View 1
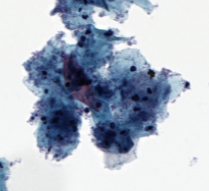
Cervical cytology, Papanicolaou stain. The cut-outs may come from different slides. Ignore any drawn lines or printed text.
Read as Gardnerella vaginalis.
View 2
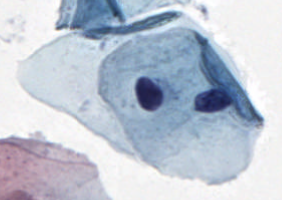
This shows intermediate squamous cell(s).
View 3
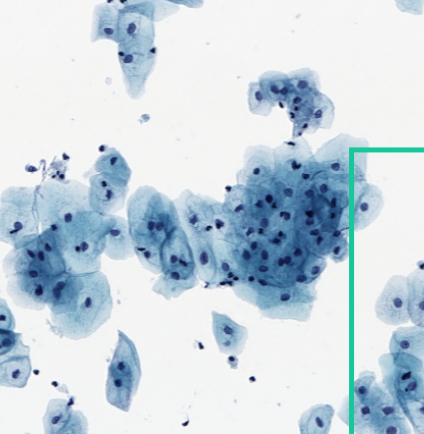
This shows intermediate squamous cell(s).
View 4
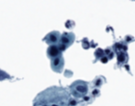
This shows squamous metaplasia.
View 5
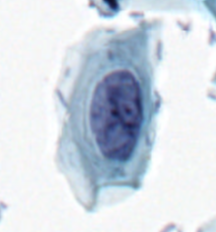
The finding here is LSIL.
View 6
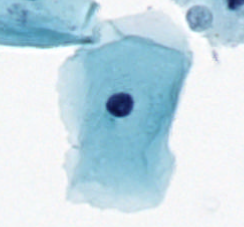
Read as superficial squamous cell(s).